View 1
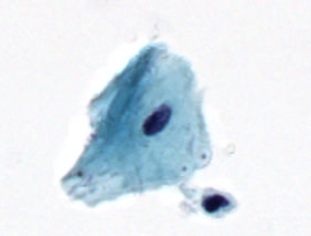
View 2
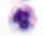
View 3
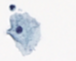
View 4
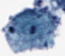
Gynecologic cytology (Pap test).
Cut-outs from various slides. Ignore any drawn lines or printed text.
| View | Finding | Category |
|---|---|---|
| 1 | intermediate squamous cell(s) | normal cellular component |
| 2 | neutrophil(s) | - |
| 3 | intermediate squamous cell(s) | normal cellular component |
| 4 | Gardnerella vaginalis (shift in flora suggestive of bacterial vaginosis) | organism |